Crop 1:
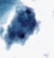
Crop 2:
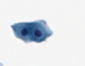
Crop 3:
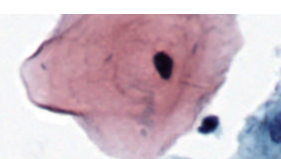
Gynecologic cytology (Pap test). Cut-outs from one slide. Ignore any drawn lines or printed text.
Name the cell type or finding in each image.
Crop 1: squamous metaplasia
Crop 2: parabasal cell(s)
Crop 3: superficial squamous cell(s)